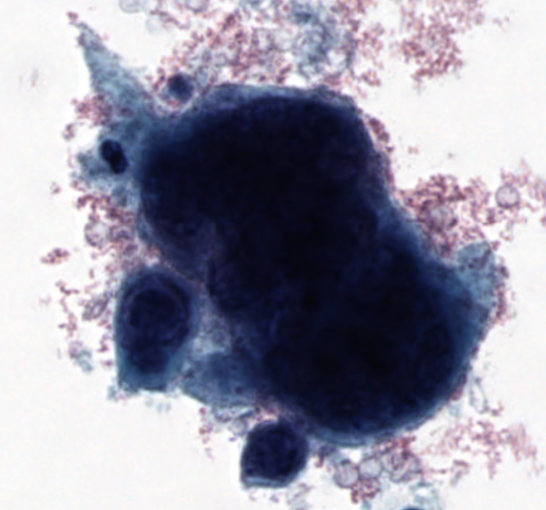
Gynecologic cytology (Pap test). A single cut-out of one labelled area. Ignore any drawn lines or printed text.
Finding: HSV-infected cell(s)
Category: organism